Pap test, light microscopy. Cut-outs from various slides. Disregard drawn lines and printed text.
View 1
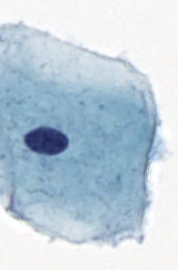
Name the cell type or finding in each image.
Intermediate squamous cell(s).
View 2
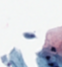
Trichomonas vaginalis.
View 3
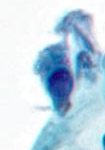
This shows endocervical glandular cell(s).
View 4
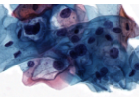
LSIL.